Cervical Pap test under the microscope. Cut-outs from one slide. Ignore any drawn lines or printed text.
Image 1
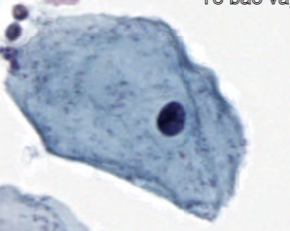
Intermediate squamous cell(s). Category: normal cellular component.
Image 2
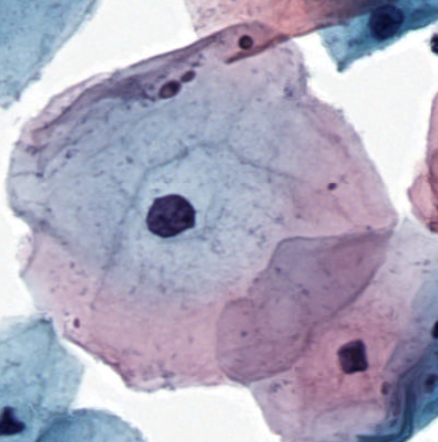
The finding here is intermediate squamous cell(s).
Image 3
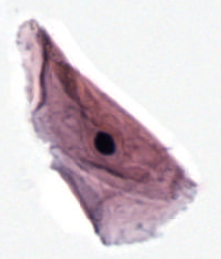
The finding here is superficial squamous cell(s).
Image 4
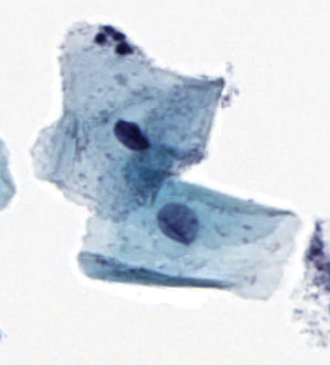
Intermediate squamous cell(s).
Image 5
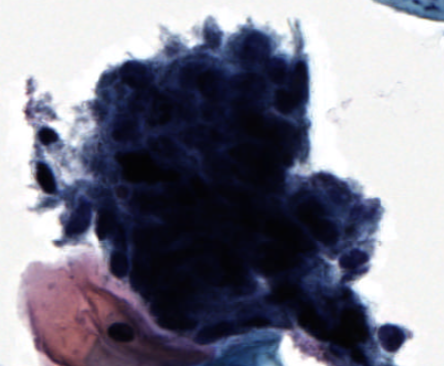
Endocervical glandular cell(s).